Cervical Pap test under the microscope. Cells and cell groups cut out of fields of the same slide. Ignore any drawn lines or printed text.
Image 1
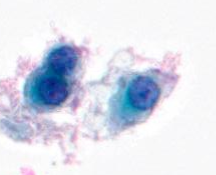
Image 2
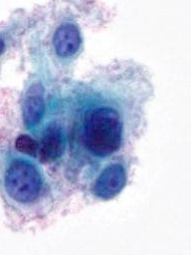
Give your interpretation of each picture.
Image 1: LSIL
Image 2: HSIL